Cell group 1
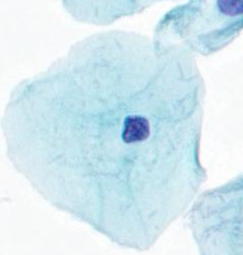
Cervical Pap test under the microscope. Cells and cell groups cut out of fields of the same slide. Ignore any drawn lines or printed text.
Seen here: intermediate squamous cell(s) (category: normal cellular component).
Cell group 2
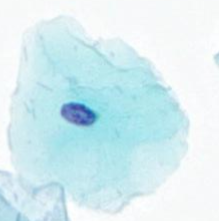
Interpretation: intermediate squamous cell(s).
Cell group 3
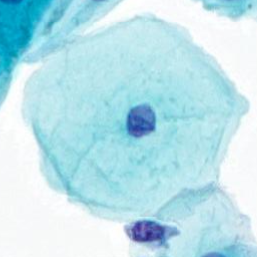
The finding here is intermediate squamous cell(s).
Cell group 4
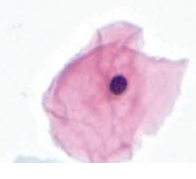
This shows superficial squamous cell(s).